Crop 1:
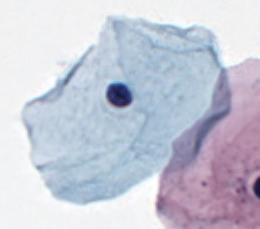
Papanicolaou-stained cervical cytology.
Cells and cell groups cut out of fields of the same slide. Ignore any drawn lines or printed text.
Seen here: intermediate squamous cell(s) (category: normal cellular component).
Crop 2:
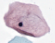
Seen here: superficial squamous cell(s) (category: normal cellular component).
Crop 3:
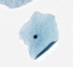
Superficial squamous cell(s).
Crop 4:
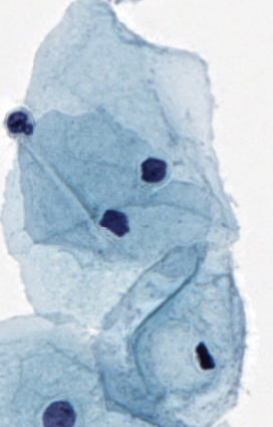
Interpretation: intermediate squamous cell(s).
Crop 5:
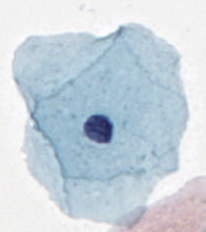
Intermediate squamous cell(s).
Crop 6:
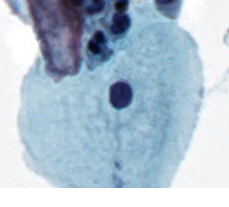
Superficial squamous cell(s).
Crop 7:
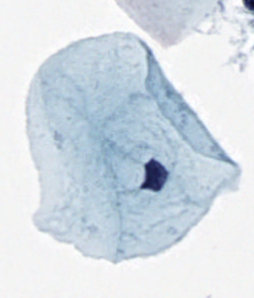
The finding here is intermediate squamous cell(s).
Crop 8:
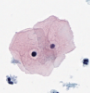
This shows superficial squamous cell(s).